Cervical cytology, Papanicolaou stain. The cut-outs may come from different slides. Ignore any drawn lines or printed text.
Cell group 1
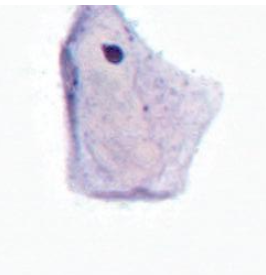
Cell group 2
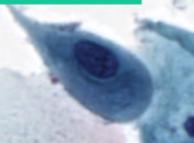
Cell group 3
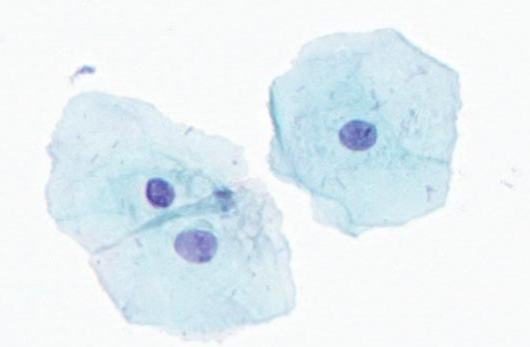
Cell group 1: superficial squamous cell(s)
Cell group 2: squamous metaplasia
Cell group 3: intermediate squamous cell(s)